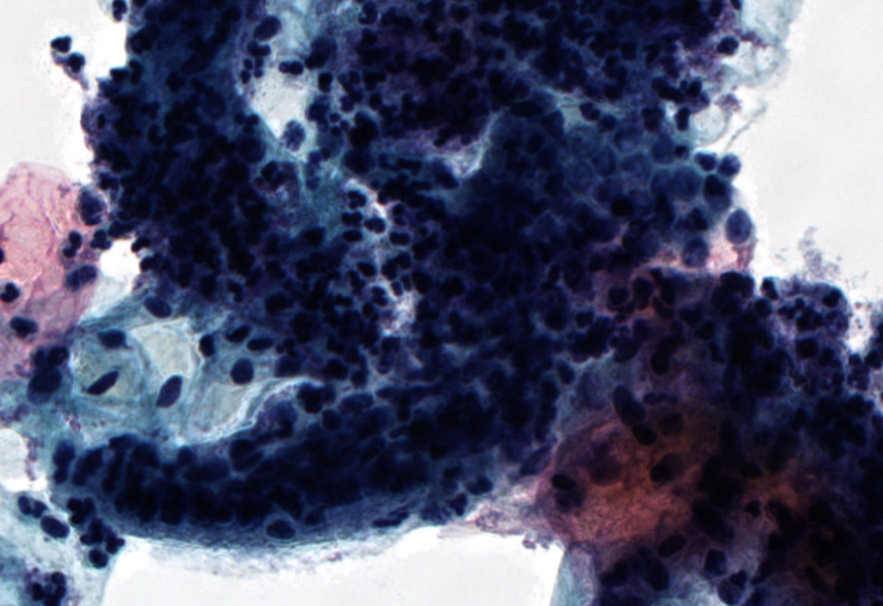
Pap test, light microscopy.
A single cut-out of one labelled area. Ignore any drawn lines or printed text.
Interpretation: endocervical glandular cell(s).